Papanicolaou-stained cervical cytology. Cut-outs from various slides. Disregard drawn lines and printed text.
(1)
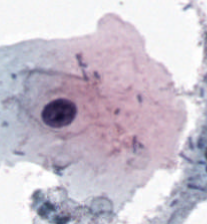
Finding: superficial squamous cell(s)
Category: normal cellular component
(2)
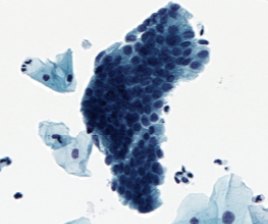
Finding: endocervical cell(s)
Category: normal cellular component
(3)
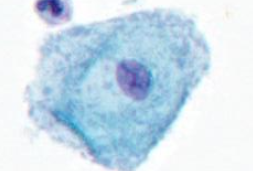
Finding: shift in flora suggestive of bacterial vaginosis
Category: organism